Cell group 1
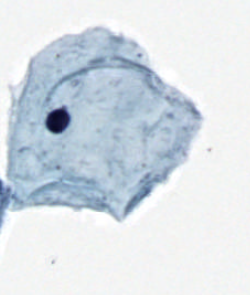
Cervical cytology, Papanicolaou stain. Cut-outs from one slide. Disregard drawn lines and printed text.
The finding here is superficial squamous cell(s).
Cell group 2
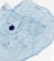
Seen here: superficial squamous cell(s) (category: normal cellular component).
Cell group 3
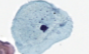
Seen here: superficial squamous cell(s) (category: normal cellular component).
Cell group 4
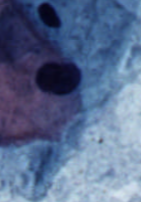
Interpretation: intermediate squamous cell(s).
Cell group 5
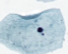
Seen here: superficial squamous cell(s) (category: normal cellular component).